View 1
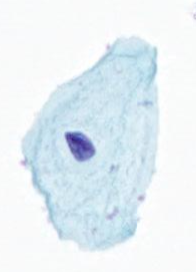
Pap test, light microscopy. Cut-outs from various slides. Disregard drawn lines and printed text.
Intermediate squamous cell(s).
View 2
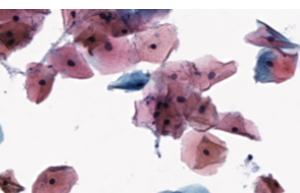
This shows fungal organisms morphologically consistent with Candida spp.
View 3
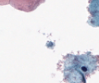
Interpretation: Trichomonas vaginalis.
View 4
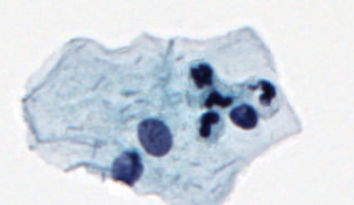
The finding here is intermediate squamous cell(s).
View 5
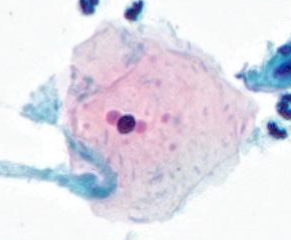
Interpretation: superficial squamous cell(s).
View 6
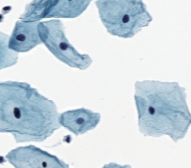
Read as intermediate squamous cell(s).
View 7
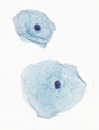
The finding here is intermediate squamous cell(s).
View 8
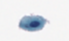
Squamous metaplasia.